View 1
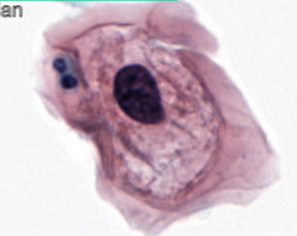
Papanicolaou-stained cervical cytology.
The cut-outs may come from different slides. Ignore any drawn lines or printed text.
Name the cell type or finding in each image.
This shows low-grade squamous intraepithelial lesion (LSIL).
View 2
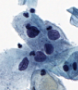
This shows low-grade squamous intraepithelial lesion (LSIL).
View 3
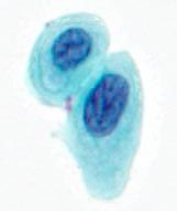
Atypical squamous cells, cannot exclude HSIL (ASC-H). Category: epithelial cell abnormality, squamous.
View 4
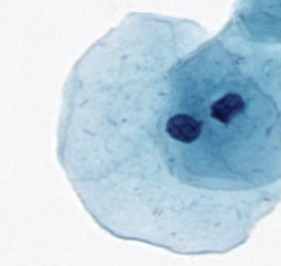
Superficial squamous cell(s). Category: normal cellular component.
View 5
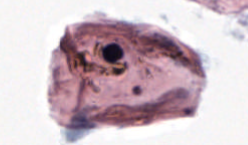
Superficial squamous cell(s).
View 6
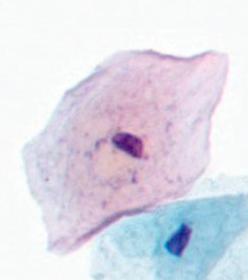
Interpretation: superficial squamous cell(s).